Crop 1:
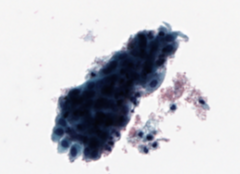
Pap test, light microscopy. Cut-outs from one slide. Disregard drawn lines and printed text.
Finding: squamous metaplasia
Category: non-neoplastic finding
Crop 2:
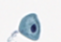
Finding: parabasal cell(s)
Category: normal cellular component
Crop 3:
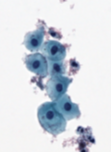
Finding: parabasal cell(s)
Category: normal cellular component
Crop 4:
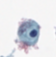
Finding: parabasal cell(s)
Category: normal cellular component